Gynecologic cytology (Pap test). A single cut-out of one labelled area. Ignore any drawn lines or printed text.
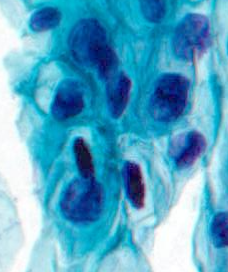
Finding: low-grade squamous intraepithelial lesion (LSIL)
Category: epithelial cell abnormality, squamous